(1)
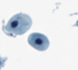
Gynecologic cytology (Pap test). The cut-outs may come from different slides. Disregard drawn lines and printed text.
Finding: squamous metaplasia
Category: non-neoplastic finding
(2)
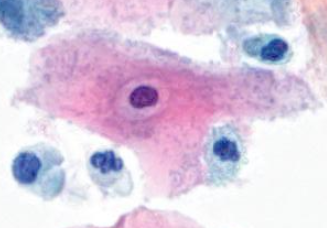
Finding: squamous cell(s) with a perinuclear halo
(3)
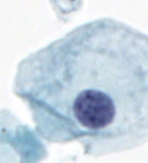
Finding: intermediate squamous cell(s)
Category: normal cellular component
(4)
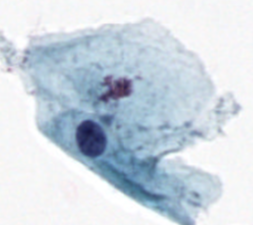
Finding: intermediate squamous cell(s)
Category: normal cellular component
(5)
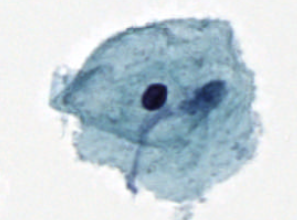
Finding: intermediate squamous cell(s)
Category: normal cellular component
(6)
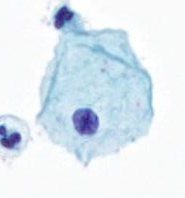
Finding: intermediate squamous cell(s)
Category: normal cellular component
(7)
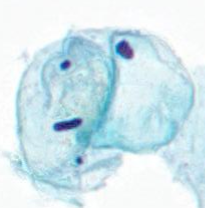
Finding: intermediate squamous cell(s)
Category: normal cellular component
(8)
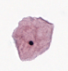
Finding: superficial squamous cell(s)
Category: normal cellular component